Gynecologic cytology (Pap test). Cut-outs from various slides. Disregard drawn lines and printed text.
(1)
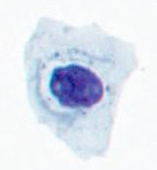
This shows low-grade squamous intraepithelial lesion (LSIL).
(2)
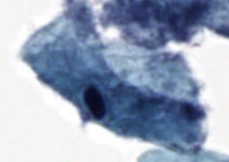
This shows superficial squamous cell(s).
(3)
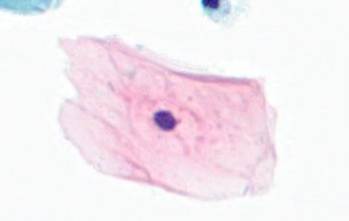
The finding here is superficial squamous cell(s).
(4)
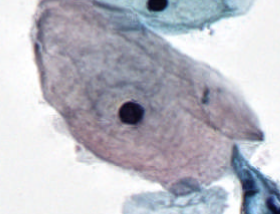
The finding here is superficial squamous cell(s).